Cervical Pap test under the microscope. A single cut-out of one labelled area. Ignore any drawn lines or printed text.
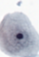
Finding: superficial squamous cell(s)
Category: normal cellular component